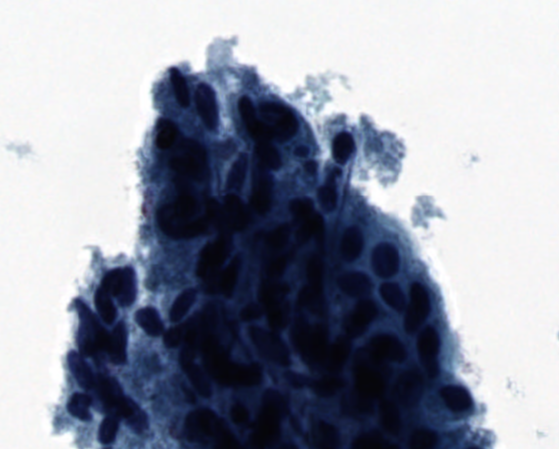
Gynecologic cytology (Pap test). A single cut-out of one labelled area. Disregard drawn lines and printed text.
{"finding": "adenocarcinoma in situ", "category": "epithelial cell abnormality, glandular"}